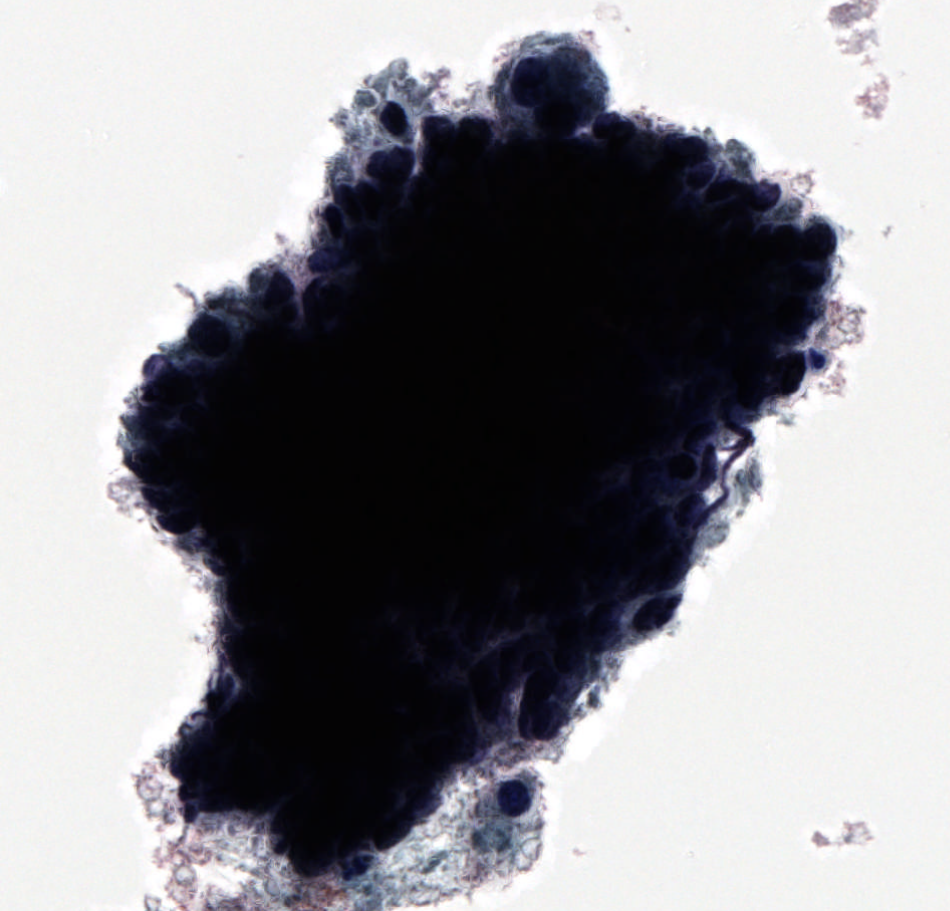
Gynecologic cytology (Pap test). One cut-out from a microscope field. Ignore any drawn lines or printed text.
Finding: HSIL
Category: epithelial cell abnormality, squamous